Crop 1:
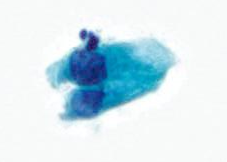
Pap test, light microscopy.
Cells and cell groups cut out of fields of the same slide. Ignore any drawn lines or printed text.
The finding here is endocervical cell(s).
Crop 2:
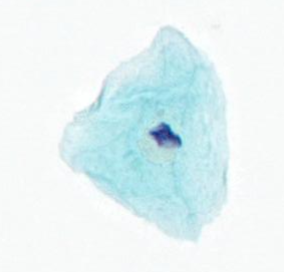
Read as superficial squamous cell(s).
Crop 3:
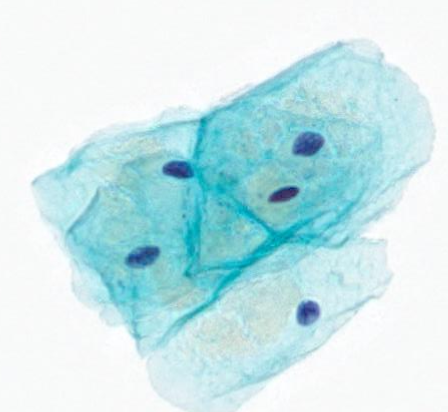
Read as intermediate squamous cell(s).
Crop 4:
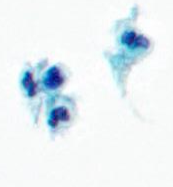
The finding here is polymorphonuclear neutrophil(s).